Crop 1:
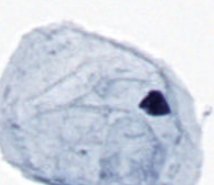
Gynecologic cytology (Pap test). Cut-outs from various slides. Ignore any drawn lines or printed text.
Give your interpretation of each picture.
Read as superficial squamous cell(s).
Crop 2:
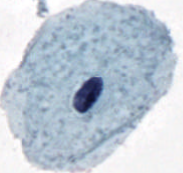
Interpretation: intermediate squamous cell(s).
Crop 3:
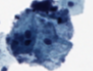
This shows Gardnerella vaginalis (shift in flora suggestive of bacterial vaginosis).